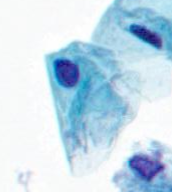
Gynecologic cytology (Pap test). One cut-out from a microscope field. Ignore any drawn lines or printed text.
The finding here is low-grade squamous intraepithelial lesion (LSIL).